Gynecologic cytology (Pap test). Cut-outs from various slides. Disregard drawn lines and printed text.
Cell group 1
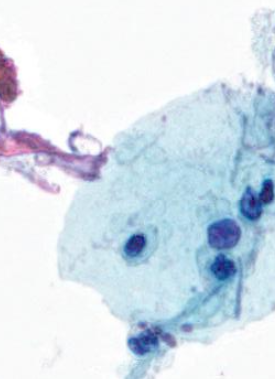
Interpretation: intermediate squamous cell(s).
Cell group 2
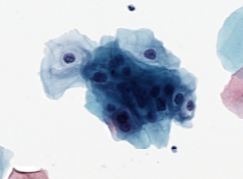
Interpretation: ASC-US.
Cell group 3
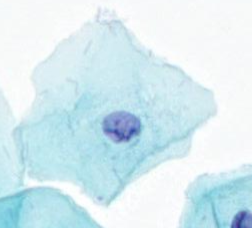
Read as intermediate squamous cell(s).
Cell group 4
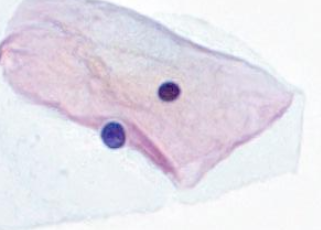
Seen here: superficial squamous cell(s) (category: normal cellular component).
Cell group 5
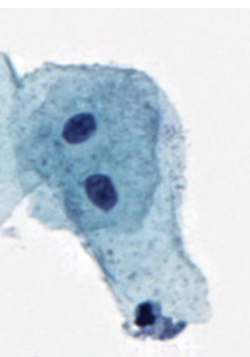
Intermediate squamous cell(s). Category: normal cellular component.
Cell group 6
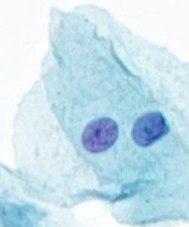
This shows intermediate squamous cell(s).
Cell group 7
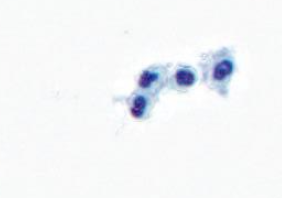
Interpretation: neutrophil(s).
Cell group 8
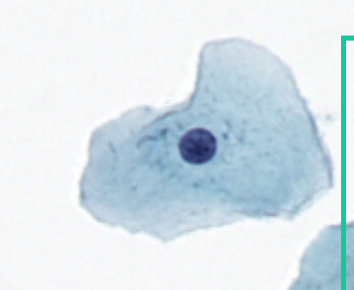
Seen here: intermediate squamous cell(s) (category: normal cellular component).